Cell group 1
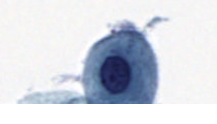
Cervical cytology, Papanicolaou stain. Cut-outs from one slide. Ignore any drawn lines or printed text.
Parabasal cell(s). Category: normal cellular component.
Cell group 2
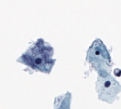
Interpretation: Gardnerella vaginalis (shift in flora suggestive of bacterial vaginosis).
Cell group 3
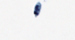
The finding here is neutrophil(s).
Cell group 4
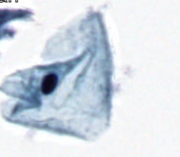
Seen here: intermediate squamous cell(s) (category: normal cellular component).
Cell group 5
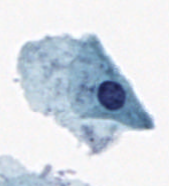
Interpretation: intermediate squamous cell(s).
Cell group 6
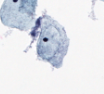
Gardnerella vaginalis (shift in flora suggestive of bacterial vaginosis). Category: organism.